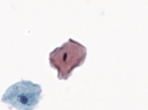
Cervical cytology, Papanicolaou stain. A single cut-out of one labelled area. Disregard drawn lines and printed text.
The finding here is keratotic change.